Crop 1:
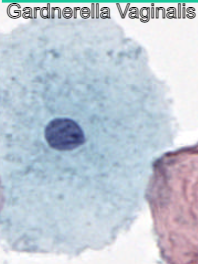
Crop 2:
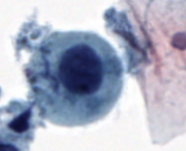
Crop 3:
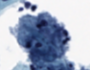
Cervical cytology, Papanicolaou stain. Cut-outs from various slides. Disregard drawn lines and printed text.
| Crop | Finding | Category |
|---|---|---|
| 1 | intermediate squamous cell(s) | normal cellular component |
| 2 | squamous metaplasia | non-neoplastic finding |
| 3 | shift in flora suggestive of bacterial vaginosis | organism |